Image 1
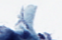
Cervical cytology, Papanicolaou stain.
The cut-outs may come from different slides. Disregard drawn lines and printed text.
{"finding": "Candida spp.", "category": "organism"}
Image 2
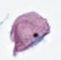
{"finding": "superficial squamous cell(s)", "category": "normal cellular component"}
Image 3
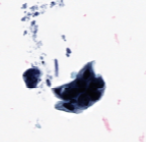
{"finding": "HSIL", "category": "epithelial cell abnormality, squamous"}
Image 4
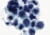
{"finding": "HSIL", "category": "epithelial cell abnormality, squamous"}
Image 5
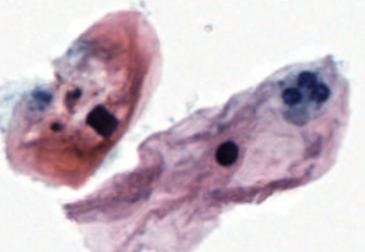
{"finding": "superficial squamous cell(s)", "category": "normal cellular component"}
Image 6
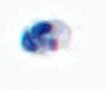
{"finding": "neutrophil(s)"}